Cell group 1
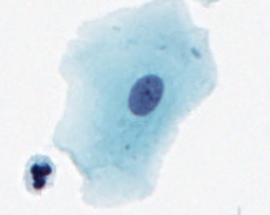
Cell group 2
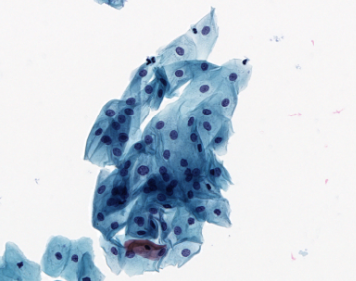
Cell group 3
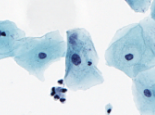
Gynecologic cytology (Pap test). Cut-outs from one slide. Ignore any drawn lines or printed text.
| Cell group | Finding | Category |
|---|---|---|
| 1 | intermediate squamous cell(s) | normal cellular component |
| 2 | intermediate squamous cell(s) | normal cellular component |
| 3 | intermediate squamous cell(s) | normal cellular component |